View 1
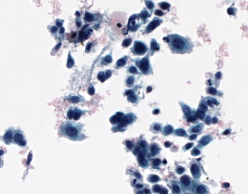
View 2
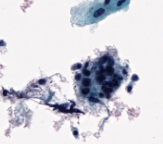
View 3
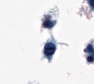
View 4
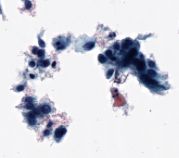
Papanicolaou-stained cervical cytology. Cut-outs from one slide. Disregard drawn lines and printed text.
View 1: squamous cell carcinoma (SCC)
View 2: ASC-H
View 3: HSIL
View 4: squamous cell carcinoma (SCC)